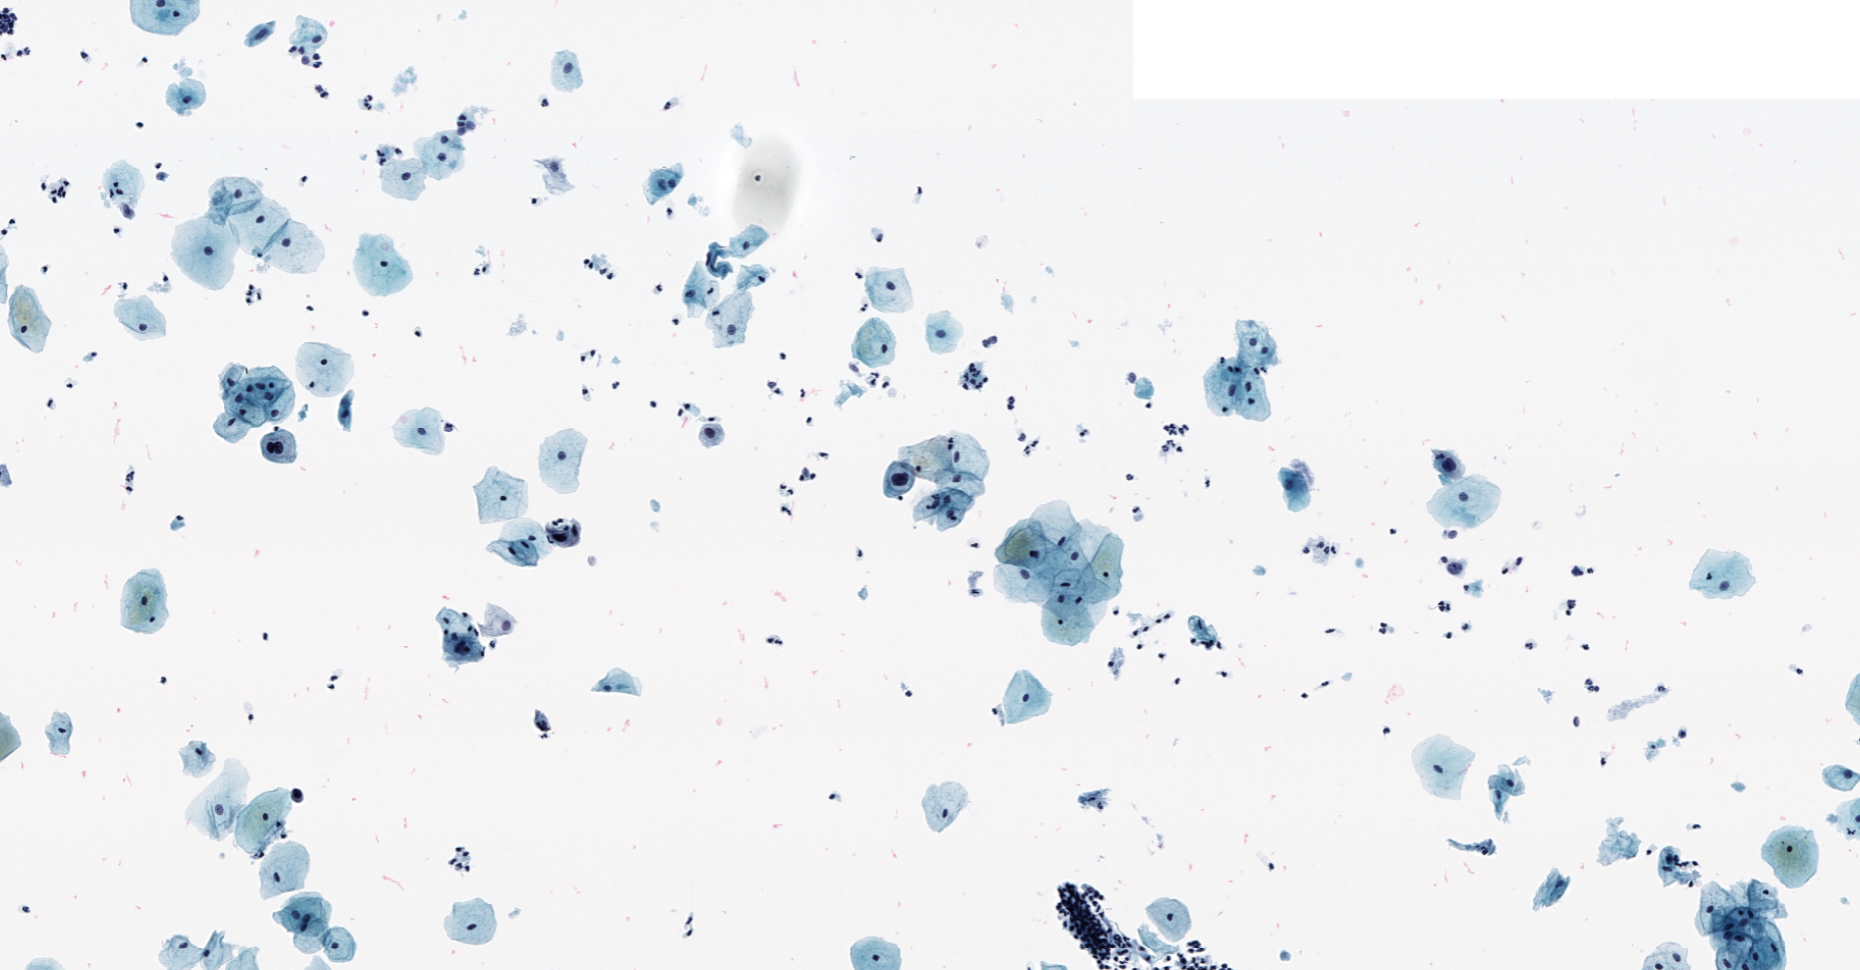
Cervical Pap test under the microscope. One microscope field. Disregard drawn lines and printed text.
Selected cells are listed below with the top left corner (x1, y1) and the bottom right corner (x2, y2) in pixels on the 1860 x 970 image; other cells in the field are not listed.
1. Atypical squamous cells, cannot exclude HSIL (ASC-H): x1=857, y1=429, x2=975, y2=534